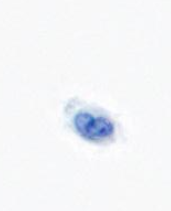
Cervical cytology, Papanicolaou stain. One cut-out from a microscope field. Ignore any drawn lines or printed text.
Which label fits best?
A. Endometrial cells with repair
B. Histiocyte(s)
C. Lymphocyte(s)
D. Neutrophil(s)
B. Histiocyte(s)